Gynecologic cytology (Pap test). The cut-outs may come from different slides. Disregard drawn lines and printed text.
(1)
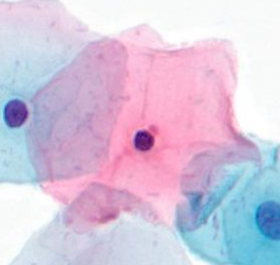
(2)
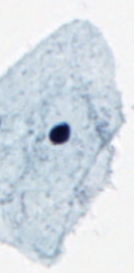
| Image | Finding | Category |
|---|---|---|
| 1 | superficial squamous cell(s) | normal cellular component |
| 2 | superficial squamous cell(s) | normal cellular component |